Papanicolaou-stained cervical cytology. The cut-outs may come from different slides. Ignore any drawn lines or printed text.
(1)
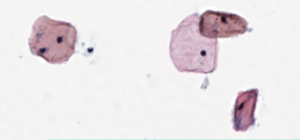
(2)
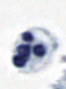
Image 1: superficial squamous cell(s)
Image 2: polymorphonuclear neutrophil(s)